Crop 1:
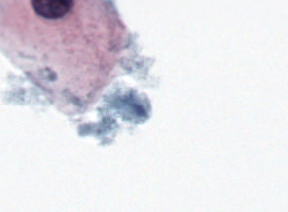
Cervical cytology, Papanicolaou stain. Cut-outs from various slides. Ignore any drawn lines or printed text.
{"finding": "Trichomonas vaginalis", "category": "organism"}
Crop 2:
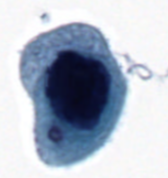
{"finding": "HSIL", "category": "epithelial cell abnormality, squamous"}
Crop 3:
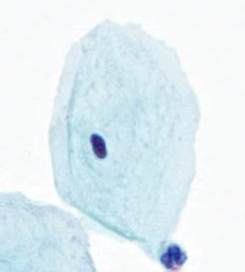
{"finding": "superficial squamous cell(s)", "category": "normal cellular component"}
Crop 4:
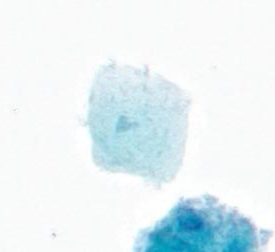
{"finding": "superficial squamous cell(s)", "category": "normal cellular component"}
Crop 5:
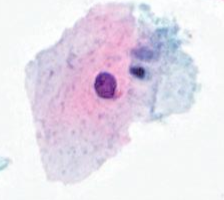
{"finding": "superficial squamous cell(s)", "category": "normal cellular component"}
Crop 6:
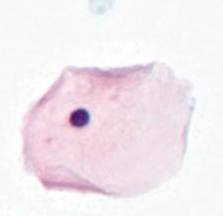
{"finding": "superficial squamous cell(s)", "category": "normal cellular component"}
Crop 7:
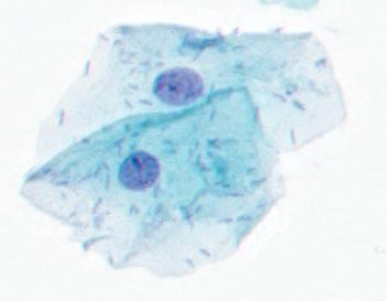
{"finding": "intermediate squamous cell(s)", "category": "normal cellular component"}
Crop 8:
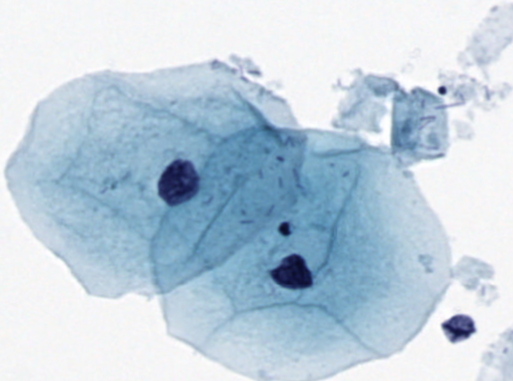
{"finding": "intermediate squamous cell(s)", "category": "normal cellular component"}